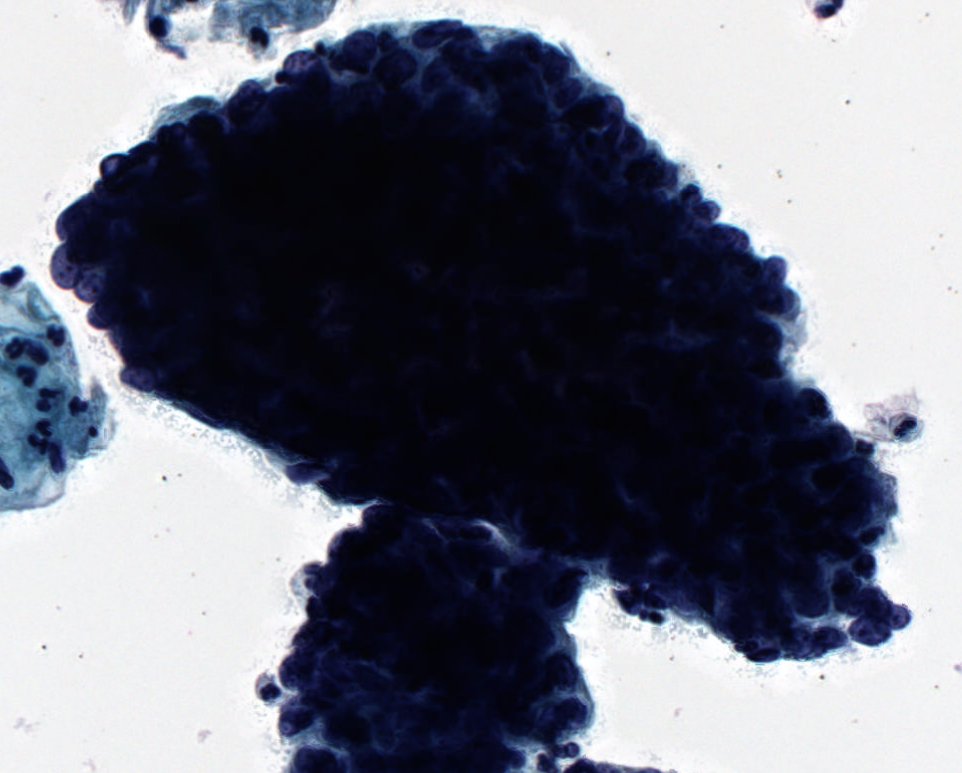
Pap test, light microscopy.
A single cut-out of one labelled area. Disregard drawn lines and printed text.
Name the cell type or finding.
This shows endometrial cells.